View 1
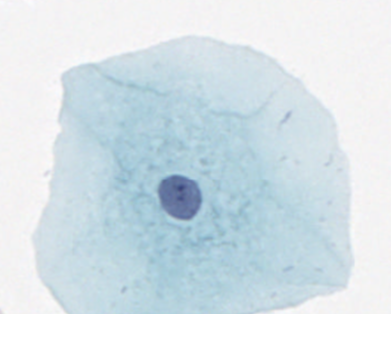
Papanicolaou-stained cervical cytology.
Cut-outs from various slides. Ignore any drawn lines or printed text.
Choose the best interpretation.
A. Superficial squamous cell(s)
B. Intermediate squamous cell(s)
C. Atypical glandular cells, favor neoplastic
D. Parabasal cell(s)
B. Intermediate squamous cell(s)
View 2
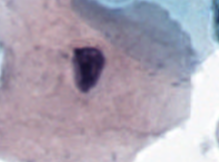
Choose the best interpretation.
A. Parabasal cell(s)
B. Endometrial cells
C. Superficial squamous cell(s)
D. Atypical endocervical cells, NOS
C. Superficial squamous cell(s)